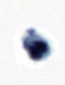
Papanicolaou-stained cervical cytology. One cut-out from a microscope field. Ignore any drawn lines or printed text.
{"finding": "neutrophil(s)"}